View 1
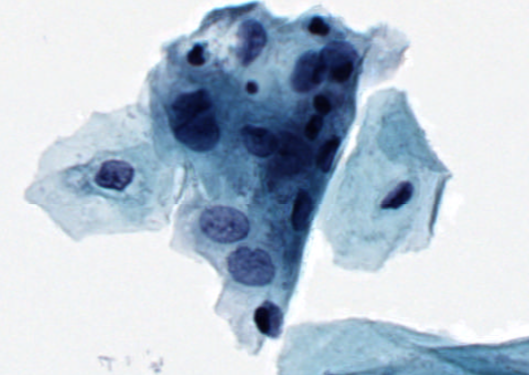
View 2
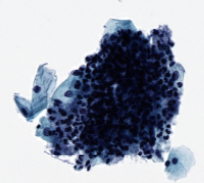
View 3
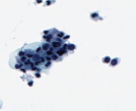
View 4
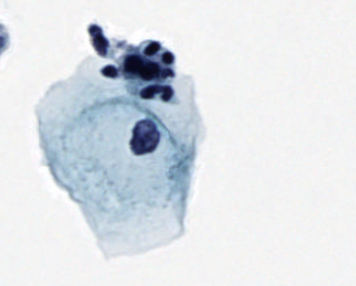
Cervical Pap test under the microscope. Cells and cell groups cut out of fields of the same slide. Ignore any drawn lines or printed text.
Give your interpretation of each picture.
View 1: intermediate squamous cell(s)
View 2: neutrophil(s)
View 3: neutrophil(s)
View 4: intermediate squamous cell(s)